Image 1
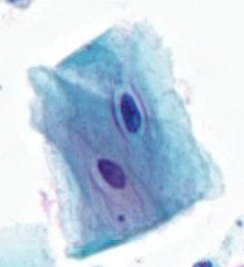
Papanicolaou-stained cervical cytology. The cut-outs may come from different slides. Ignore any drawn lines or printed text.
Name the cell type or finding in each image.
Squamous cell(s) with a perinuclear halo.
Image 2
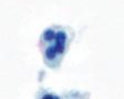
Polymorphonuclear neutrophil(s).
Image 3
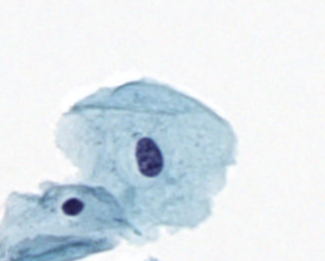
Intermediate squamous cell(s).
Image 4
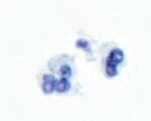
Polymorphonuclear neutrophil(s).
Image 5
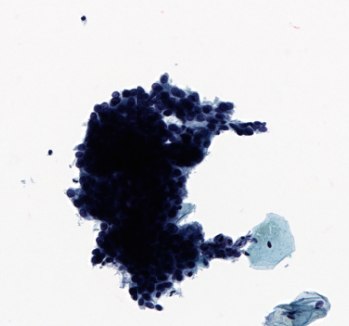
Atypical squamous cells, cannot exclude HSIL (ASC-H).
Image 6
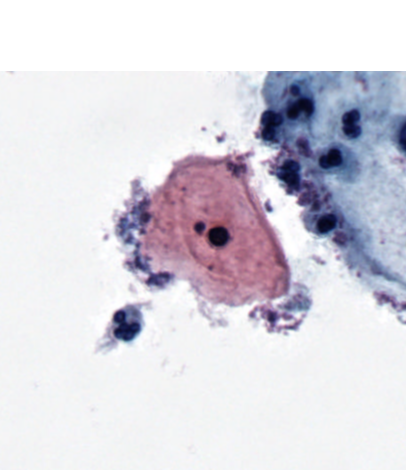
Seen here: superficial squamous cell(s) (category: normal cellular component).